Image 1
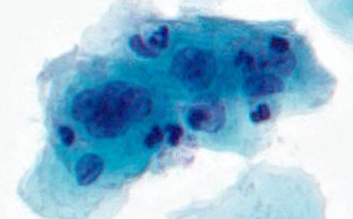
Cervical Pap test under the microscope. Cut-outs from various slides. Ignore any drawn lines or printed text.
Seen here: intermediate squamous cell(s) (category: normal cellular component).
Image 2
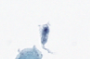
Trichomonas vaginalis.
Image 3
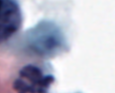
Trichomonas vaginalis.
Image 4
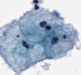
This shows Gardnerella vaginalis (shift in flora suggestive of bacterial vaginosis).
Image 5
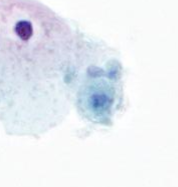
Interpretation: Trichomonas vaginalis.